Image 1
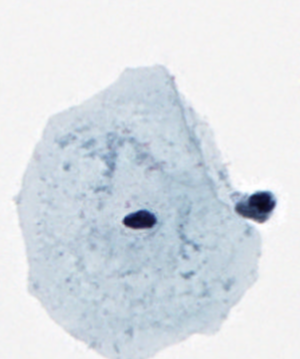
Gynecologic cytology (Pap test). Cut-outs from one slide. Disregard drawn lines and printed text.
{"finding": "superficial squamous cell(s)", "category": "normal cellular component"}
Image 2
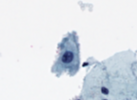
{"finding": "intermediate squamous cell(s)", "category": "normal cellular component"}
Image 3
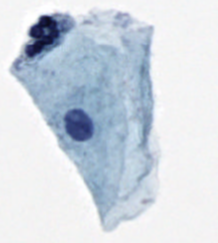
{"finding": "intermediate squamous cell(s)", "category": "normal cellular component"}
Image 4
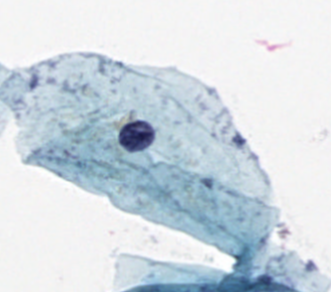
{"finding": "intermediate squamous cell(s)", "category": "normal cellular component"}
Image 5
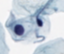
{"finding": "intermediate squamous cell(s)", "category": "normal cellular component"}